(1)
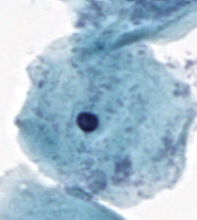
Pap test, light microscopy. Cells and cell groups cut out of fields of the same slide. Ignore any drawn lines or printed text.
Finding: superficial squamous cell(s)
Category: normal cellular component
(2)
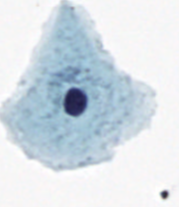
Finding: superficial squamous cell(s)
Category: normal cellular component